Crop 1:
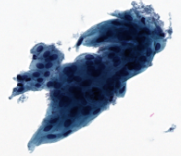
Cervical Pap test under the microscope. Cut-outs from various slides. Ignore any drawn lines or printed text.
The finding here is parabasal cell(s).
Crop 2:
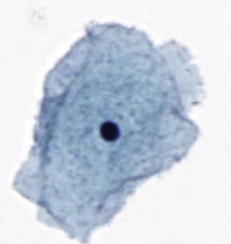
Read as superficial squamous cell(s).
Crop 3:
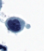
Seen here: high-grade squamous intraepithelial lesion (HSIL) (category: epithelial cell abnormality, squamous).